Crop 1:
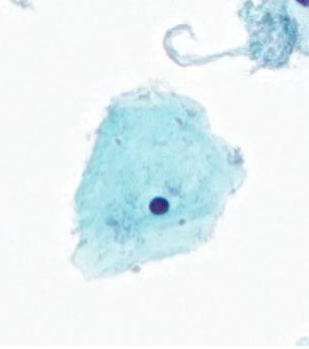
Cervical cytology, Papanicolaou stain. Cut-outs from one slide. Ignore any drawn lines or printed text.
Interpretation: superficial squamous cell(s).
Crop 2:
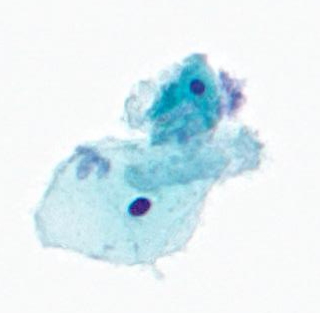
Read as superficial squamous cell(s).
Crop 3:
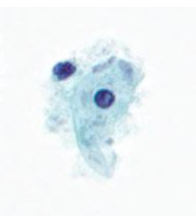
Seen here: superficial squamous cell(s) (category: normal cellular component).
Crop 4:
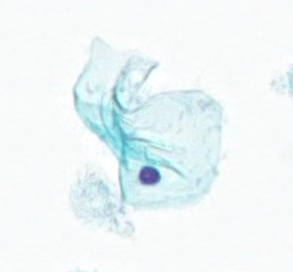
This shows superficial squamous cell(s).
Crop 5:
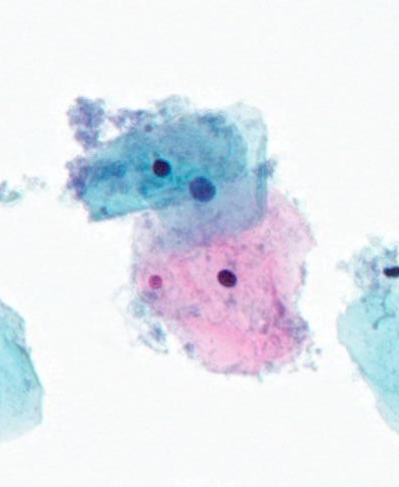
This shows shift in flora suggestive of bacterial vaginosis.